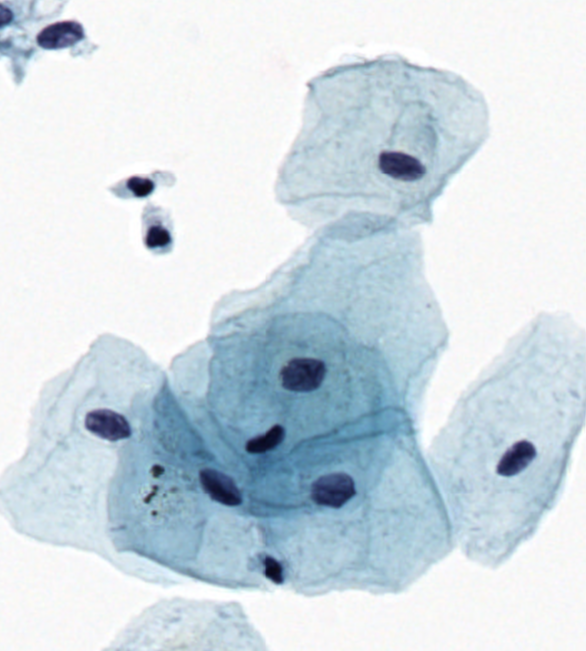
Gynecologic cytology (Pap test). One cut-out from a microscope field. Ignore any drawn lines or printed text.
Intermediate squamous cell(s). Category: normal cellular component.